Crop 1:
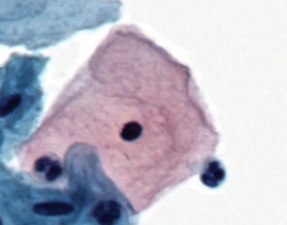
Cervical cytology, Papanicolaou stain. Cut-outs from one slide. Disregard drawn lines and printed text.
Seen here: superficial squamous cell(s) (category: normal cellular component).
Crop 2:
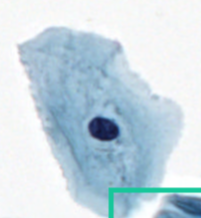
Intermediate squamous cell(s).